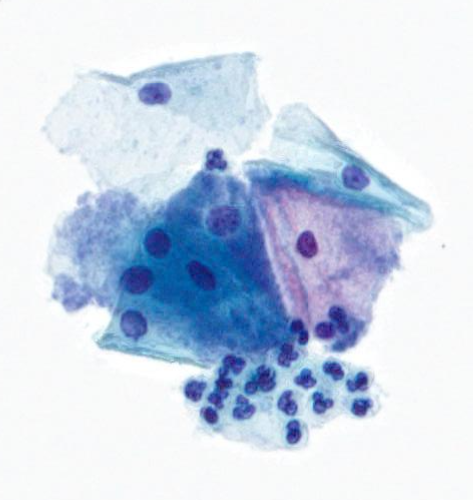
Pap test, light microscopy.
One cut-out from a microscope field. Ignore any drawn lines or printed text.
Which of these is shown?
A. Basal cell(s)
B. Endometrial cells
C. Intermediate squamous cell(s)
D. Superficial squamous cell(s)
C. Intermediate squamous cell(s)